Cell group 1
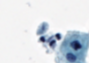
Cervical cytology, Papanicolaou stain.
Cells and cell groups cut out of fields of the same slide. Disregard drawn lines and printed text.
Finding: Trichomonas vaginalis
Category: organism
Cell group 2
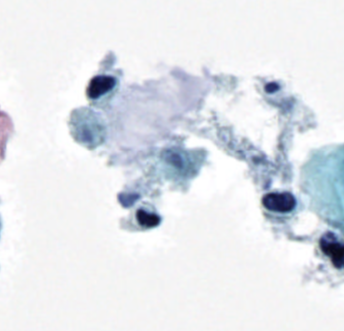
Finding: Trichomonas vaginalis
Category: organism
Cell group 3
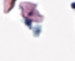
Finding: Trichomonas vaginalis
Category: organism
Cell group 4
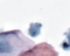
Finding: Trichomonas vaginalis
Category: organism
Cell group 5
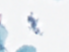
Finding: Trichomonas vaginalis
Category: organism